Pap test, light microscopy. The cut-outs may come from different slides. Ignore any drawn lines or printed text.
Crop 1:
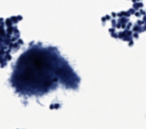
Interpretation: bacteria morphologically consistent with Actinomyces spp.
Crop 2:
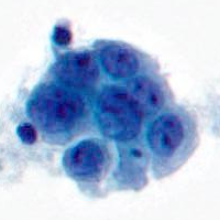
Interpretation: endocervical glandular cell(s).